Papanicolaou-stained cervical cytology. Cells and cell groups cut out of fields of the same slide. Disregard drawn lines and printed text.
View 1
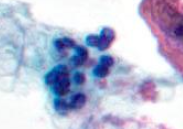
The finding here is polymorphonuclear neutrophil(s).
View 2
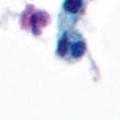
Read as polymorphonuclear neutrophil(s).
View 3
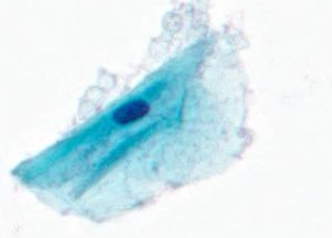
This shows intermediate squamous cell(s).
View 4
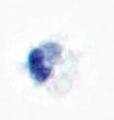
The finding here is polymorphonuclear neutrophil(s).
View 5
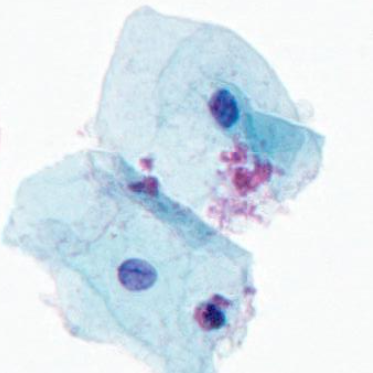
Interpretation: intermediate squamous cell(s).